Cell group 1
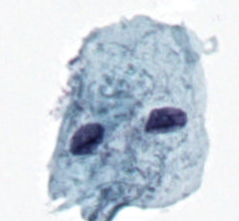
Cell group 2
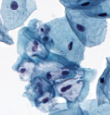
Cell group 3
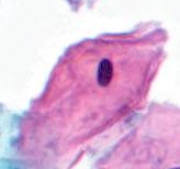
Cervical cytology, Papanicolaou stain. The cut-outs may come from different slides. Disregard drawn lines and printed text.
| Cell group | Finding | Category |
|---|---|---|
| 1 | intermediate squamous cell(s) | normal cellular component |
| 2 | LSIL | epithelial cell abnormality, squamous |
| 3 | superficial squamous cell(s) | normal cellular component |